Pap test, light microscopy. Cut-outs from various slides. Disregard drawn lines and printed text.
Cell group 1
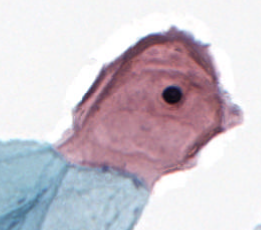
Read as superficial squamous cell(s).
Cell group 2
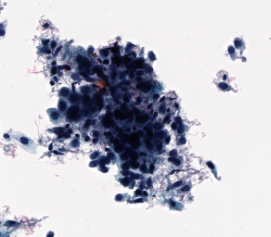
Interpretation: squamous cell carcinoma (SCC).
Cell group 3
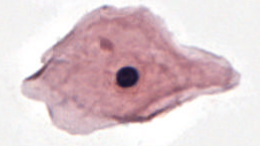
Interpretation: superficial squamous cell(s).
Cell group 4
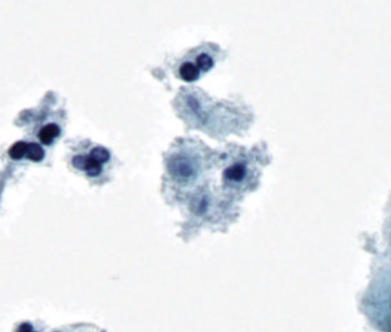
The finding here is Trichomonas vaginalis.
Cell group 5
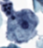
The finding here is shift in flora suggestive of bacterial vaginosis.